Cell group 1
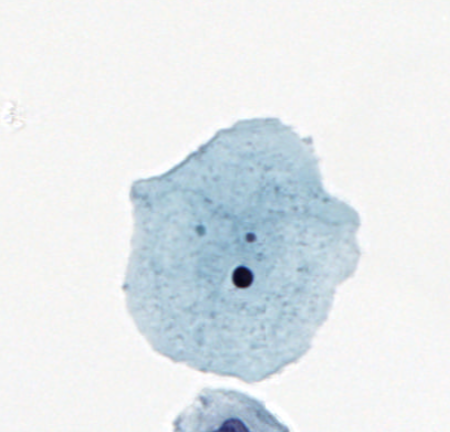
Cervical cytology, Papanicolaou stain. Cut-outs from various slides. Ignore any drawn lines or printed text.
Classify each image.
Superficial squamous cell(s). Category: normal cellular component.
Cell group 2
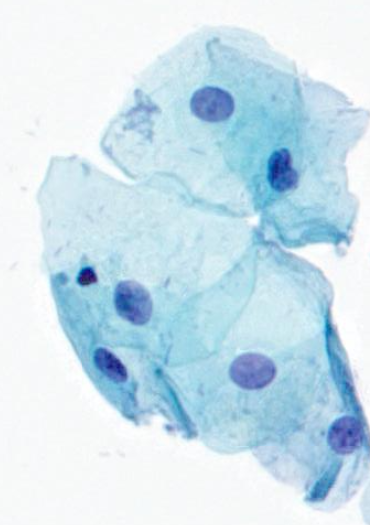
The finding here is intermediate squamous cell(s).
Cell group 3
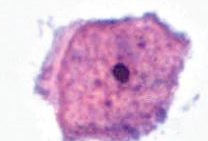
The finding here is superficial squamous cell(s).
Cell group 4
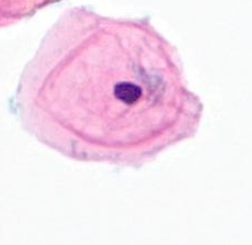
This shows superficial squamous cell(s).